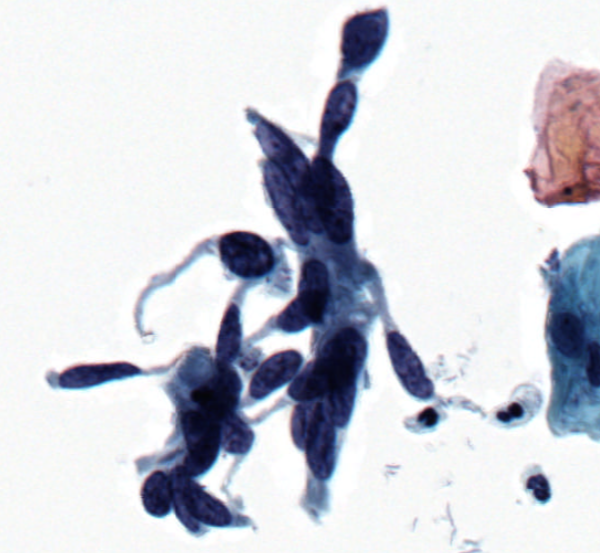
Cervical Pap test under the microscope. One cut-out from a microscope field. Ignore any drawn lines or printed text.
Interpretation: adenocarcinoma, not otherwise specified.